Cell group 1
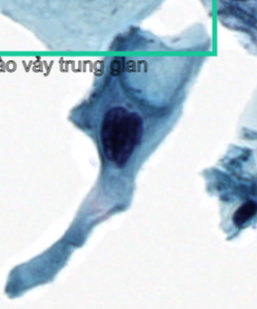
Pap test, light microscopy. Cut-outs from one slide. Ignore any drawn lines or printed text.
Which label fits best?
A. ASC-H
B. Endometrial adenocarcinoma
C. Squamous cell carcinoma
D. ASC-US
D. ASC-US
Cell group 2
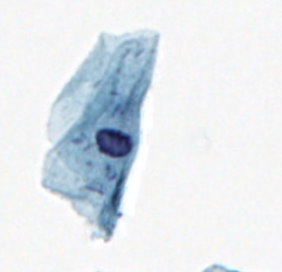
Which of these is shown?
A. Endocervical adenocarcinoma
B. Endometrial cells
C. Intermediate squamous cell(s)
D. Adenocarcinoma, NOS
C. Intermediate squamous cell(s)
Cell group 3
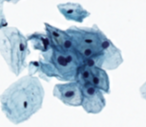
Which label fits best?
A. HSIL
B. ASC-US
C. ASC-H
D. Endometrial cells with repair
B. ASC-US